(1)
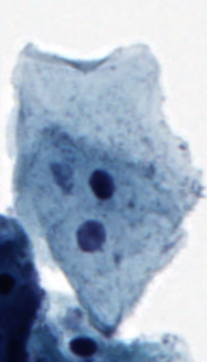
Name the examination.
Papanicolaou-stained cervical cytology.
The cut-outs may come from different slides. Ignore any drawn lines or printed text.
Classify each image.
Seen here: superficial squamous cell(s) (category: normal cellular component).
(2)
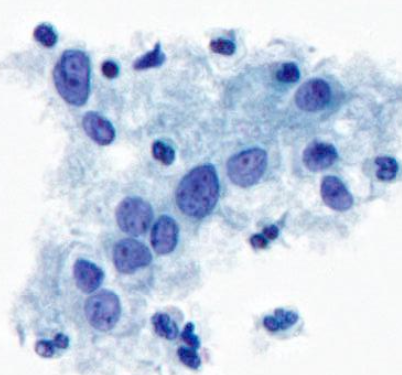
The finding here is endocervical glandular cell(s).
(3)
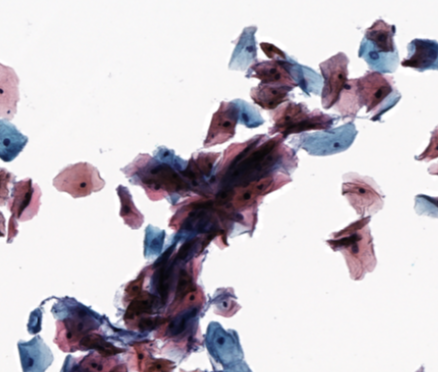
Fungal organisms morphologically consistent with Candida spp.
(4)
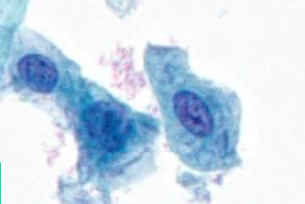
Squamous metaplasia. Category: non-neoplastic finding.
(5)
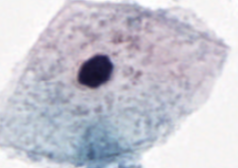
Interpretation: superficial squamous cell(s).